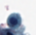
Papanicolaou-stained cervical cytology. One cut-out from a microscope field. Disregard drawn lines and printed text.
Read as parabasal cell(s).